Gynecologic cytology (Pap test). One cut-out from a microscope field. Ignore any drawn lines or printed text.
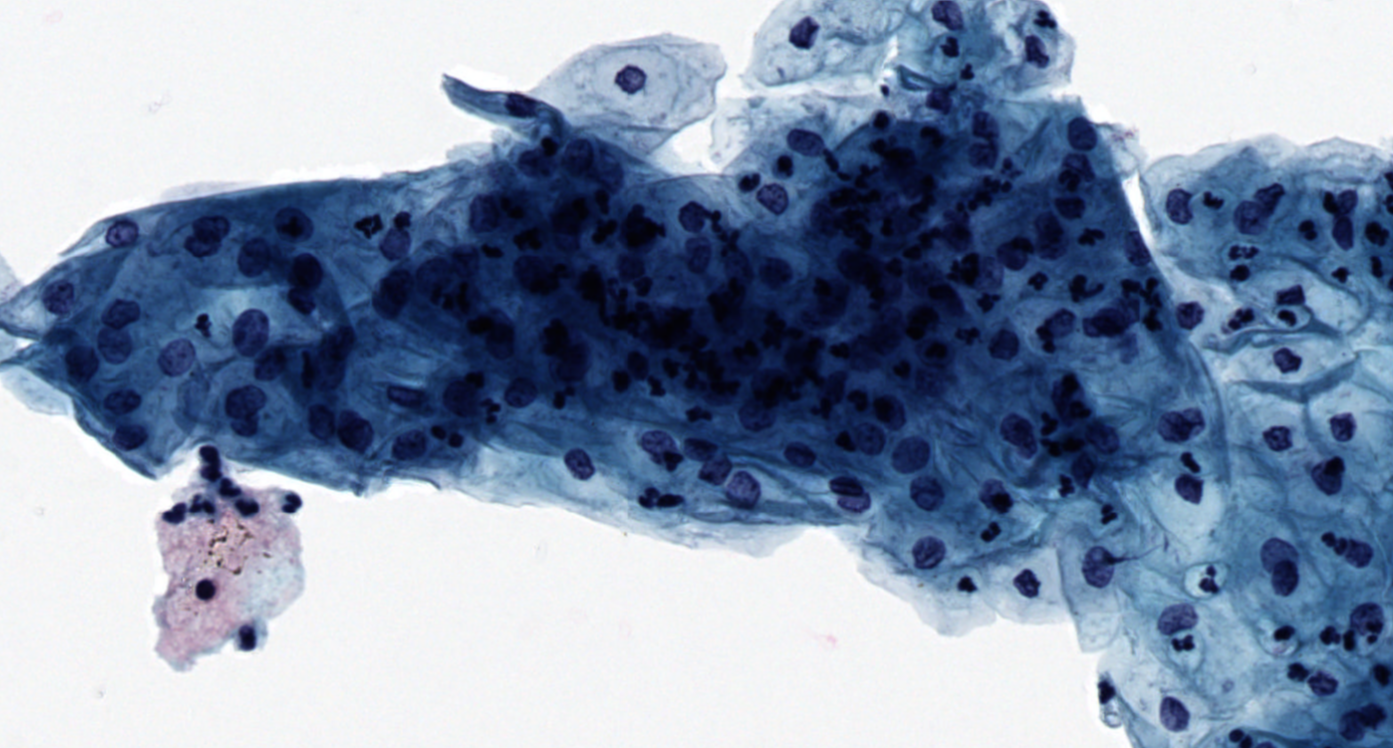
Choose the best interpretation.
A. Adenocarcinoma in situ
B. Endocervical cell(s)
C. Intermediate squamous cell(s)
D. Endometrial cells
C. Intermediate squamous cell(s)